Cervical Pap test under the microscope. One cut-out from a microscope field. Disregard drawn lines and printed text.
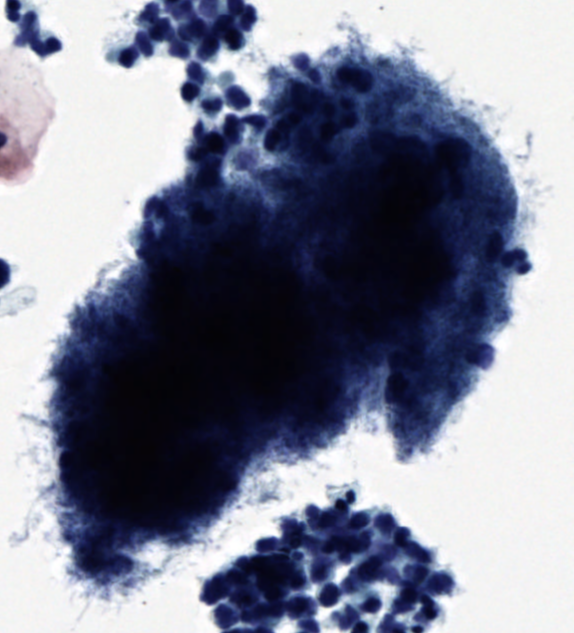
The finding here is bacteria morphologically consistent with Actinomyces spp.